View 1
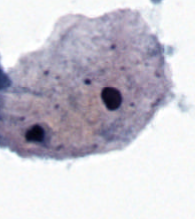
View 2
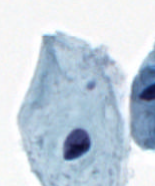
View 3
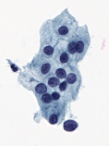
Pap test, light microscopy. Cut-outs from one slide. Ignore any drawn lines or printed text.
View 1: superficial squamous cell(s)
View 2: intermediate squamous cell(s)
View 3: LSIL